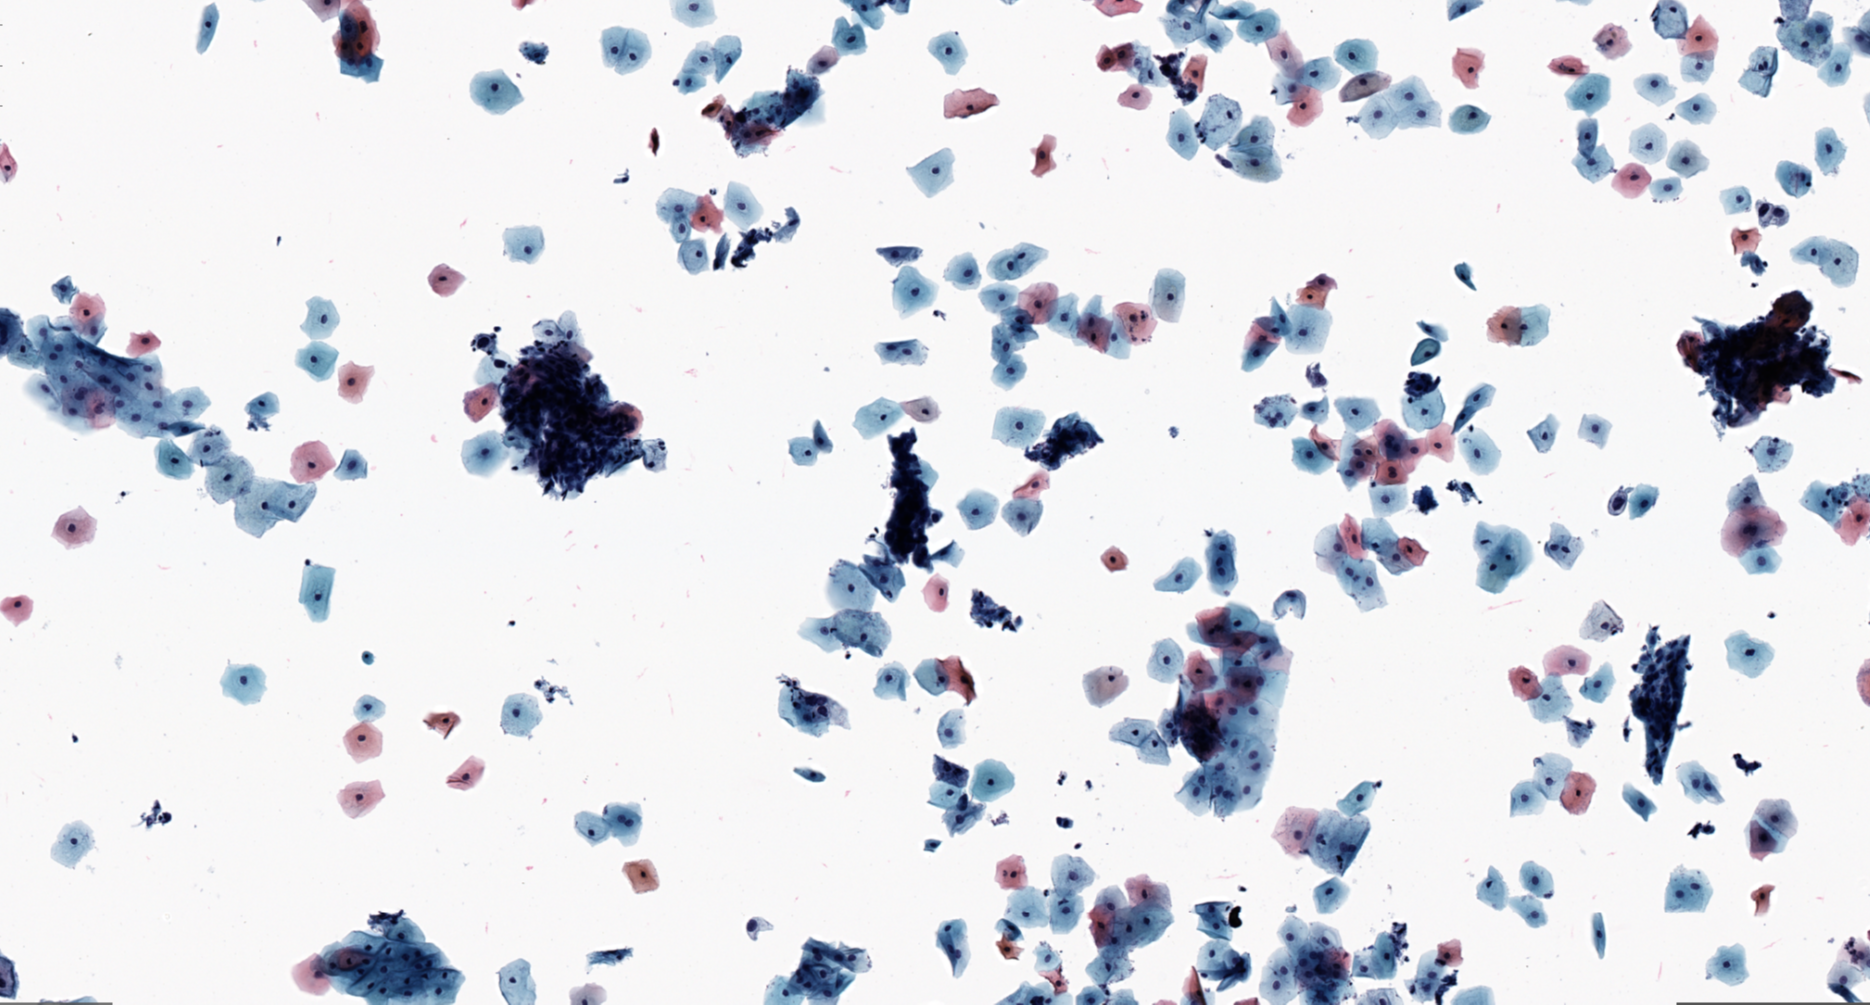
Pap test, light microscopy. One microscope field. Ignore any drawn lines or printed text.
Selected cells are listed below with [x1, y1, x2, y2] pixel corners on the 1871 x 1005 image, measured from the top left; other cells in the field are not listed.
Endocervical cell(s) at [489, 317, 663, 512]
Endocervical cell(s) at [874, 413, 950, 589]
Endocervical cell(s) at [1627, 615, 1695, 783]